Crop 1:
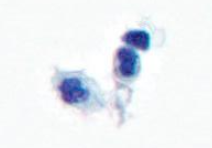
Gynecologic cytology (Pap test).
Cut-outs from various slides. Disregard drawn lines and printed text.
Polymorphonuclear neutrophil(s).
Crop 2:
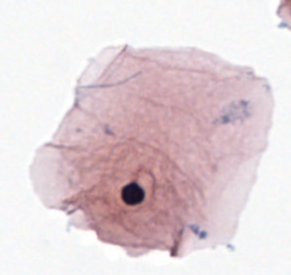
Superficial squamous cell(s).
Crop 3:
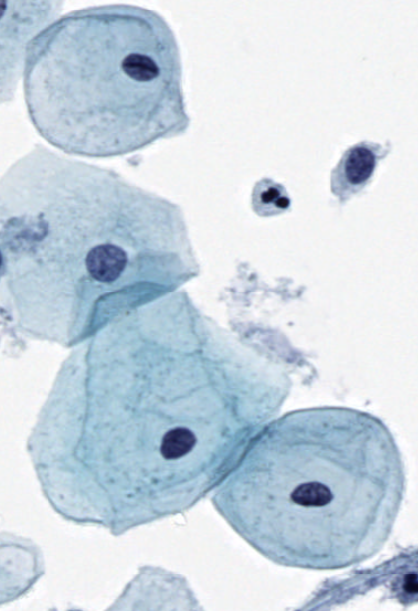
Seen here: intermediate squamous cell(s) (category: normal cellular component).
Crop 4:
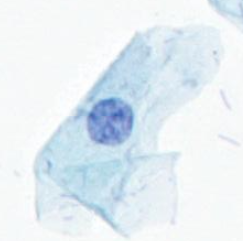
Seen here: intermediate squamous cell(s) (category: normal cellular component).